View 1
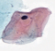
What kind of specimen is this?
Cervical cytology, Papanicolaou stain.
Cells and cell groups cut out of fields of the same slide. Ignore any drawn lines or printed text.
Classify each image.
Superficial squamous cell(s).
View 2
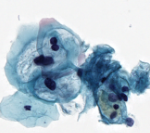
Seen here: LSIL (category: epithelial cell abnormality, squamous).
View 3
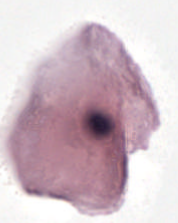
Superficial squamous cell(s). Category: normal cellular component.
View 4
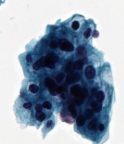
Read as LSIL.
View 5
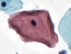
The finding here is superficial squamous cell(s).